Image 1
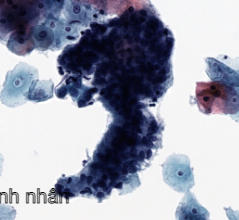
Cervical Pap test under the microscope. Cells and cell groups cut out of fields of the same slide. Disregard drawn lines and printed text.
The finding here is endocervical cell(s).
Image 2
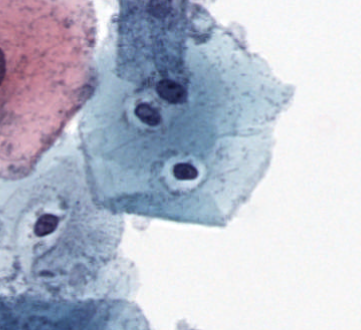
This shows squamous cell(s) with a perinuclear halo.
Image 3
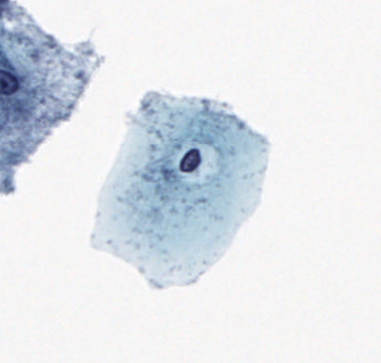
Interpretation: squamous cell(s) with a perinuclear halo.
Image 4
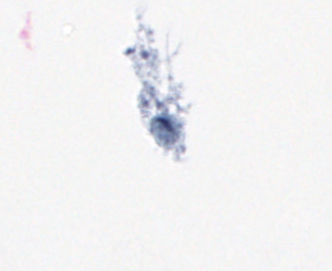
Interpretation: Trichomonas vaginalis.
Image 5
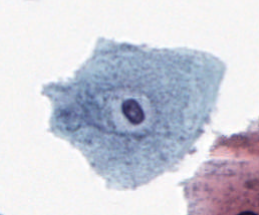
Interpretation: squamous cell(s) with a perinuclear halo.
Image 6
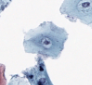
Squamous cell(s) with a perinuclear halo.
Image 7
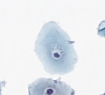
Read as squamous cell(s) with a perinuclear halo.
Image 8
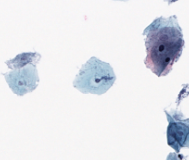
Interpretation: squamous cell(s) with a perinuclear halo.